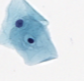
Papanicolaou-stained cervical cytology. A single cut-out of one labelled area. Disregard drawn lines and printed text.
Finding: intermediate squamous cell(s)
Category: normal cellular component